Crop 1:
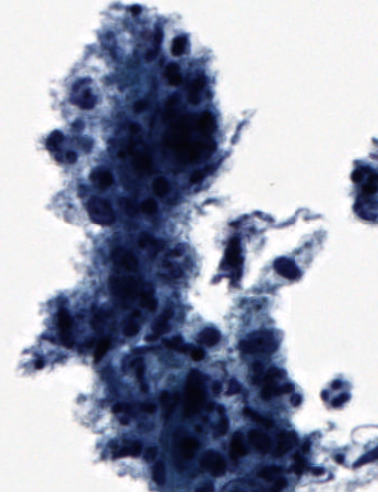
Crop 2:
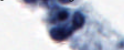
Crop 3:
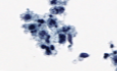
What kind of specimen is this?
Gynecologic cytology (Pap test).
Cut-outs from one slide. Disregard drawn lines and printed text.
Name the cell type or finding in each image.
Crop 1: parabasal cell(s)
Crop 2: polymorphonuclear neutrophil(s)
Crop 3: polymorphonuclear neutrophil(s)